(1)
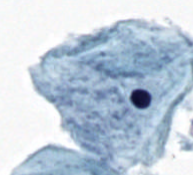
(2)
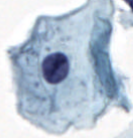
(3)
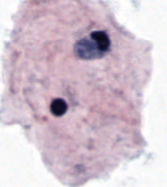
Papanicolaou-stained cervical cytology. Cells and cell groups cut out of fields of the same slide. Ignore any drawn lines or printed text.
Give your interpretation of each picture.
Image 1: superficial squamous cell(s)
Image 2: intermediate squamous cell(s)
Image 3: superficial squamous cell(s)